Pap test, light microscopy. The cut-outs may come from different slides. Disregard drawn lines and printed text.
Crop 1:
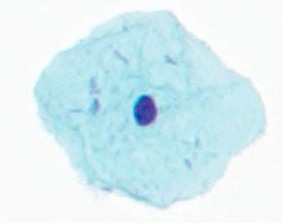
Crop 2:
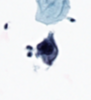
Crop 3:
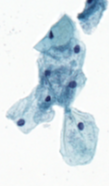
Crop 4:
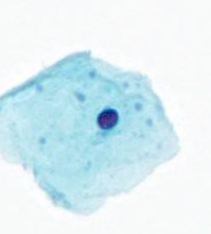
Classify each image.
Crop 1: superficial squamous cell(s)
Crop 2: LSIL
Crop 3: Gardnerella vaginalis
Crop 4: superficial squamous cell(s)